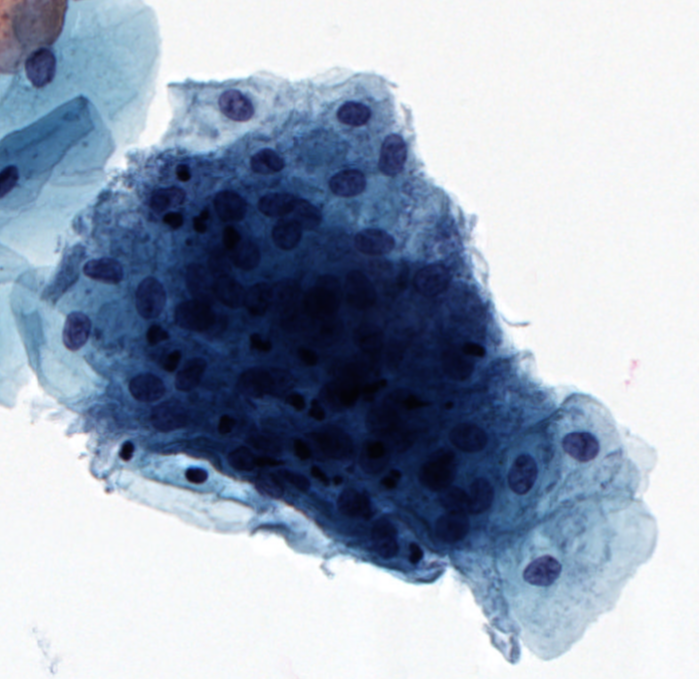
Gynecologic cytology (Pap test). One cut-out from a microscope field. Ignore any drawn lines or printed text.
ASC-US.